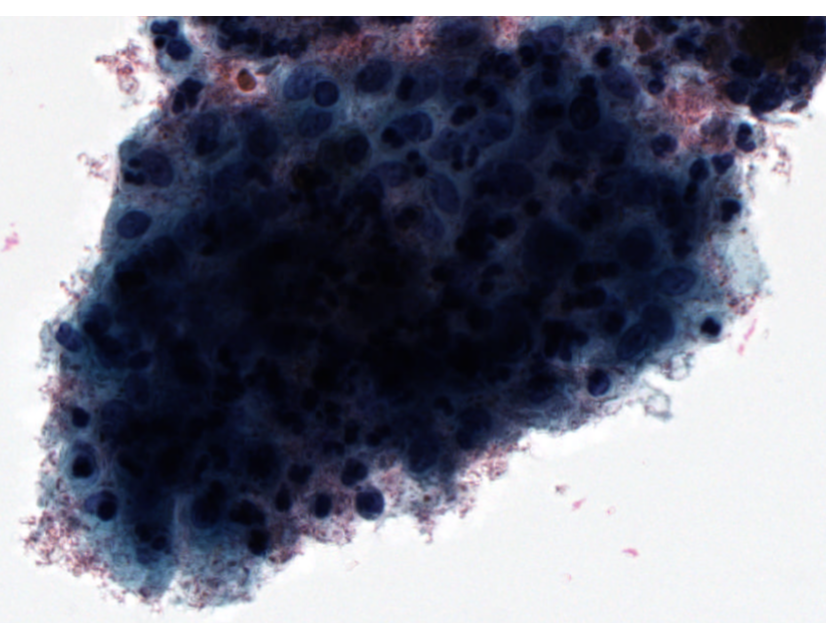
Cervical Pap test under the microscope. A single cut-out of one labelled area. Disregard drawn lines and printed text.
Read as parabasal cell(s).